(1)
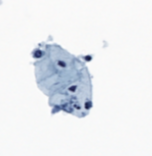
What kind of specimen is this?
Gynecologic cytology (Pap test).
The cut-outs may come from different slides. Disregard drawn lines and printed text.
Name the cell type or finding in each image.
The finding here is superficial squamous cell(s).
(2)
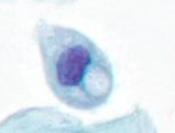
Interpretation: ASC-US.
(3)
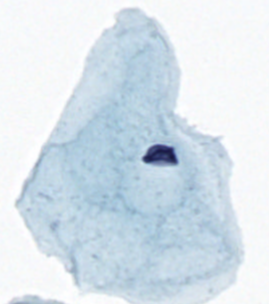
Read as intermediate squamous cell(s).
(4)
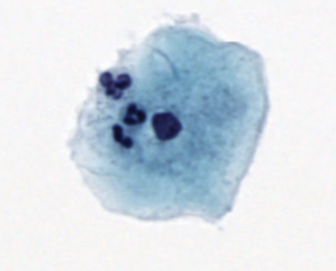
The finding here is intermediate squamous cell(s).
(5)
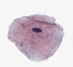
Seen here: superficial squamous cell(s) (category: normal cellular component).
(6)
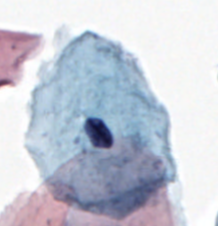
Interpretation: intermediate squamous cell(s).
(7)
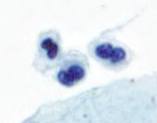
This shows neutrophil(s).
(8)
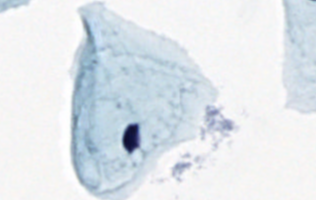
Read as superficial squamous cell(s).